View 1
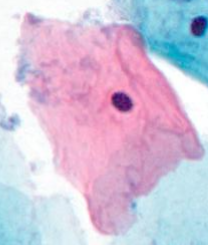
Papanicolaou-stained cervical cytology.
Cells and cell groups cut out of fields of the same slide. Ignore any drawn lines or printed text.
Read as superficial squamous cell(s).
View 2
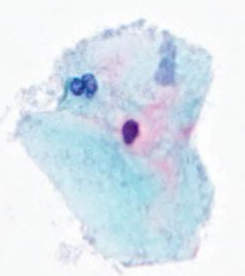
Superficial squamous cell(s).
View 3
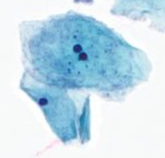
Interpretation: superficial squamous cell(s).
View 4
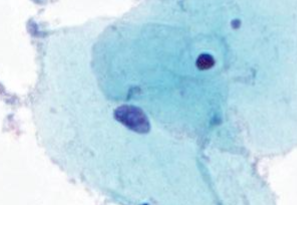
Seen here: intermediate squamous cell(s) (category: normal cellular component).
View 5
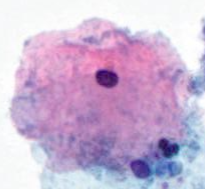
Superficial squamous cell(s). Category: normal cellular component.